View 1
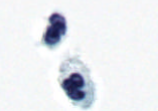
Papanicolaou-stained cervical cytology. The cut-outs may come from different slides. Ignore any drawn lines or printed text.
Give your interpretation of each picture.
This shows neutrophil(s).
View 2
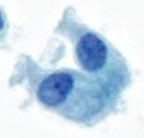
Read as tubal metaplasia.
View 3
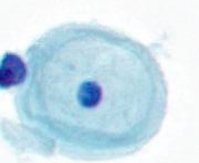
The finding here is intermediate squamous cell(s).
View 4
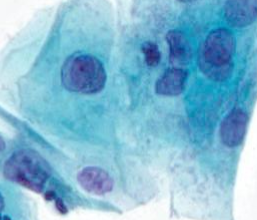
Intermediate squamous cell(s). Category: normal cellular component.
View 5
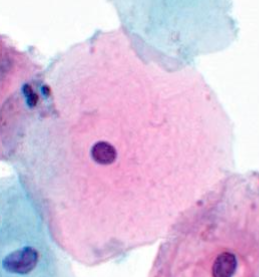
Read as superficial squamous cell(s).